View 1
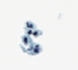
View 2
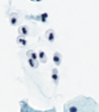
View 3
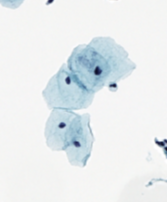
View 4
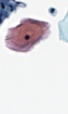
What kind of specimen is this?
Papanicolaou-stained cervical cytology.
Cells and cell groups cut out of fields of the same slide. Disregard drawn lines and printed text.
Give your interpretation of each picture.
View 1: polymorphonuclear neutrophil(s)
View 2: polymorphonuclear neutrophil(s)
View 3: intermediate squamous cell(s)
View 4: superficial squamous cell(s)